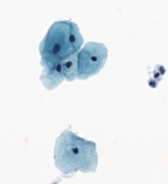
Pap test, light microscopy.
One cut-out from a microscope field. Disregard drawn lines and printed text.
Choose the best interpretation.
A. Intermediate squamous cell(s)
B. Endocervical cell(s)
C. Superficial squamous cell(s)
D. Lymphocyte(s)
A. Intermediate squamous cell(s)